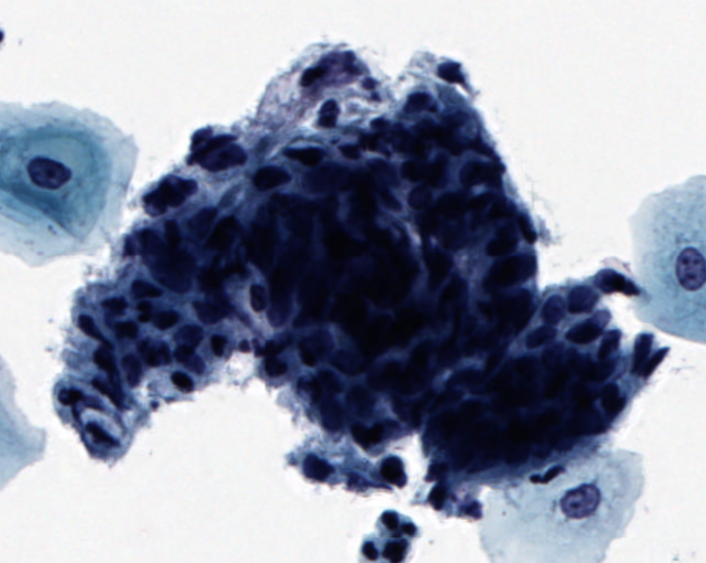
Cervical cytology, Papanicolaou stain.
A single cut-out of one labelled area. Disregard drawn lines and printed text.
Finding: endocervical glandular cell(s)
Category: normal cellular component